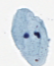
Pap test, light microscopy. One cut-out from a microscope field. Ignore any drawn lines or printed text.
Finding: superficial squamous cell(s)
Category: normal cellular component